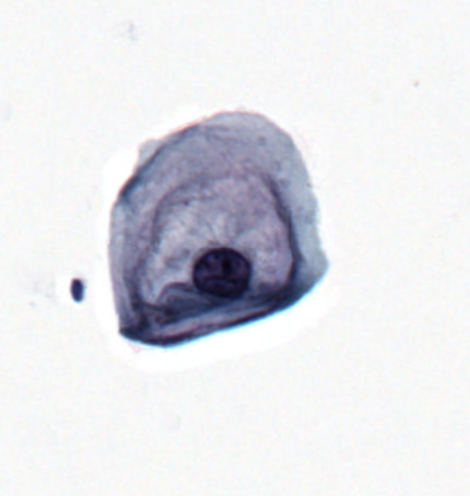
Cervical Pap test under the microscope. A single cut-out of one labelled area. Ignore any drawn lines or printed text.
LSIL.